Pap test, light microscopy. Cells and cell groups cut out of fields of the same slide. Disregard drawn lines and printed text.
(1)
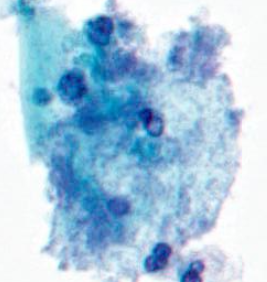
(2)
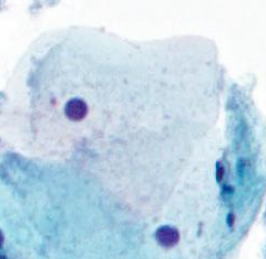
Image 1: Gardnerella vaginalis (shift in flora suggestive of bacterial vaginosis)
Image 2: superficial squamous cell(s)